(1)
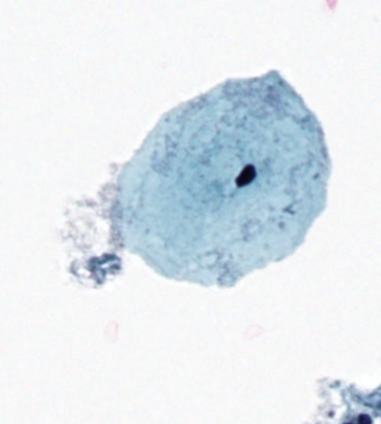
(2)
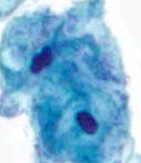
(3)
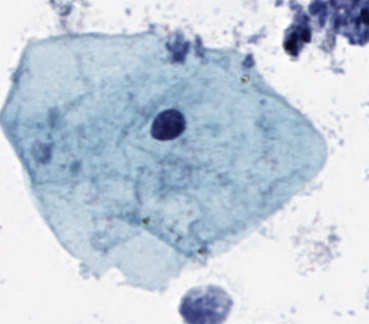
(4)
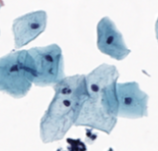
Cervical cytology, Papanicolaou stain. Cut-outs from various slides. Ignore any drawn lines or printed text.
{"image_1": "superficial squamous cell(s)", "image_2": "Gardnerella vaginalis", "image_3": "intermediate squamous cell(s)", "image_4": "intermediate squamous cell(s)"}